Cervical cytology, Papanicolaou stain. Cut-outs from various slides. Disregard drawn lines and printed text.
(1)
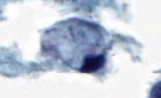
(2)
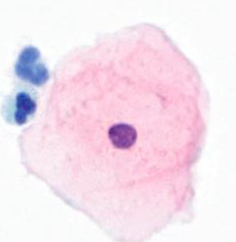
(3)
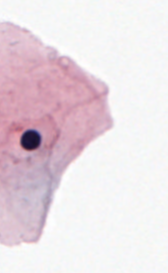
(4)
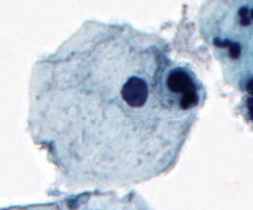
Image 1: endocervical glandular cell(s)
Image 2: superficial squamous cell(s)
Image 3: superficial squamous cell(s)
Image 4: superficial squamous cell(s)